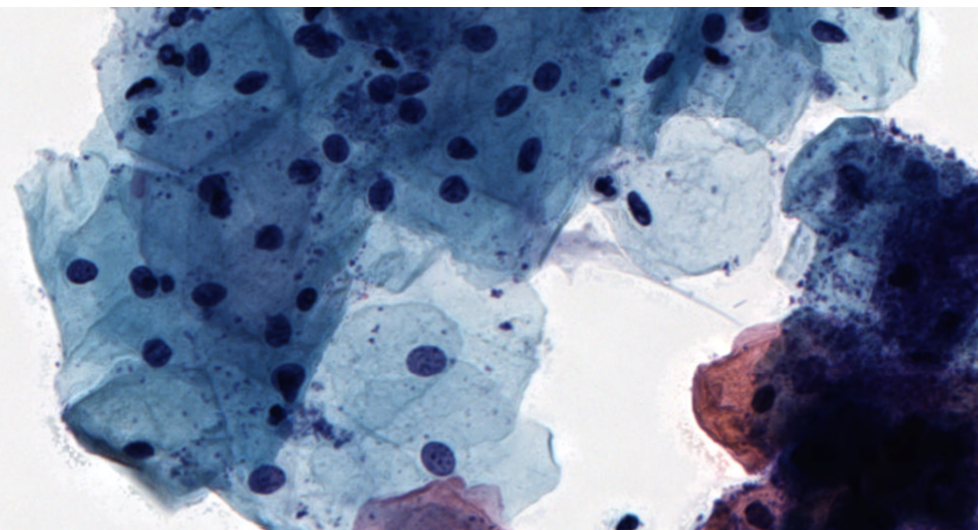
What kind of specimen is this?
Papanicolaou-stained cervical cytology.
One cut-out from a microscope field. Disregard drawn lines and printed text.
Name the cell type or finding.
This shows intermediate squamous cell(s).